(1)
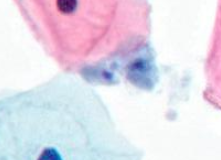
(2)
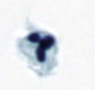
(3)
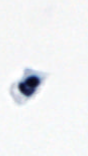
Cervical Pap test under the microscope.
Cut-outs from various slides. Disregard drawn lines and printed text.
Image 1: Trichomonas vaginalis
Image 2: neutrophil(s)
Image 3: neutrophil(s)